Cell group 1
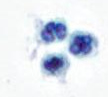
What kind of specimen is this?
Gynecologic cytology (Pap test).
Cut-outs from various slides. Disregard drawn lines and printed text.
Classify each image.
Polymorphonuclear neutrophil(s).
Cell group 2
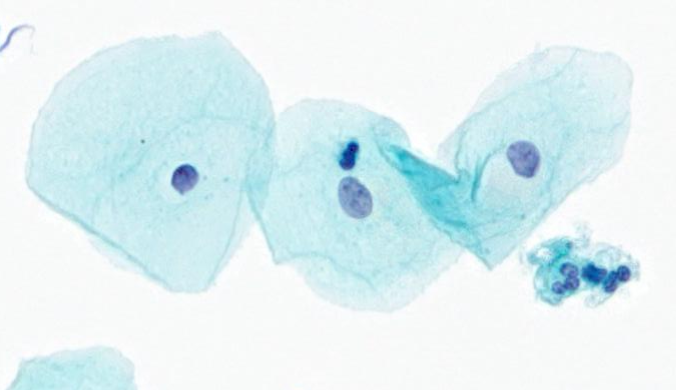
Seen here: intermediate squamous cell(s) (category: normal cellular component).
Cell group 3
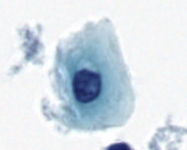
Parabasal cell(s). Category: normal cellular component.
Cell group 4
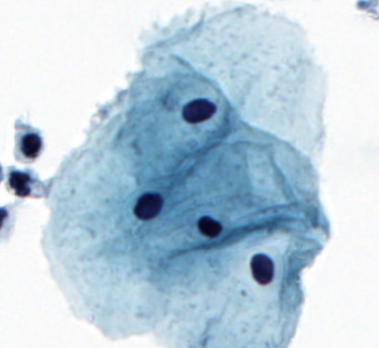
The finding here is superficial squamous cell(s).
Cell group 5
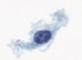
This shows ASC-H.